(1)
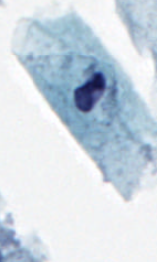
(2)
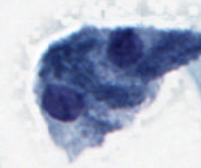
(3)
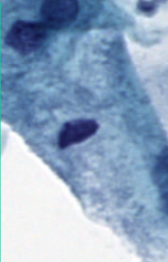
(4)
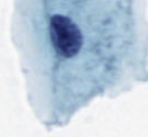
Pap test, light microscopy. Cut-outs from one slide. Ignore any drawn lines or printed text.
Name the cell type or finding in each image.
Image 1: superficial squamous cell(s)
Image 2: shift in flora suggestive of bacterial vaginosis
Image 3: shift in flora suggestive of bacterial vaginosis
Image 4: intermediate squamous cell(s)